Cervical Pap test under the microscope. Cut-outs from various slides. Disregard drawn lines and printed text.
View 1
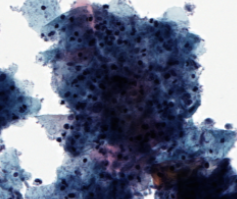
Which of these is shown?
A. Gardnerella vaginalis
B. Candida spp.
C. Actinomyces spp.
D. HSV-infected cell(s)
A. Gardnerella vaginalis
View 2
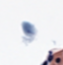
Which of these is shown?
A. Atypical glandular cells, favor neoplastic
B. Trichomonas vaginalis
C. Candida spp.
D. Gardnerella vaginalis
B. Trichomonas vaginalis